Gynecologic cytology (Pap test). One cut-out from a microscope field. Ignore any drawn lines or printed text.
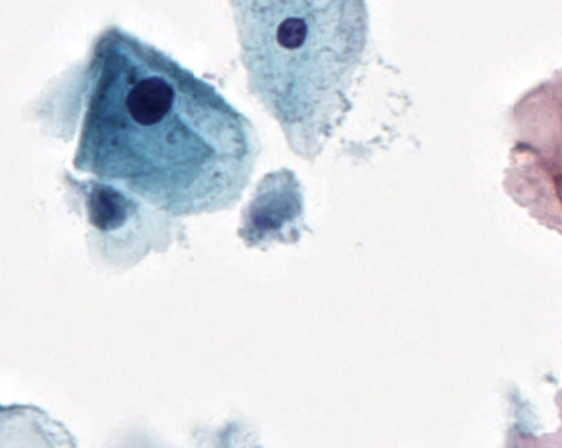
{"finding": "Trichomonas vaginalis", "category": "organism"}